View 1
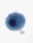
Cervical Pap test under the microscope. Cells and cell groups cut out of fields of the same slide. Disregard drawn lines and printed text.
Finding: squamous metaplasia
Category: non-neoplastic finding
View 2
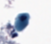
Finding: squamous metaplasia
Category: non-neoplastic finding
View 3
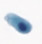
Finding: squamous metaplasia
Category: non-neoplastic finding
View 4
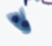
Finding: squamous metaplasia
Category: non-neoplastic finding
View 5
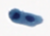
Finding: squamous metaplasia
Category: non-neoplastic finding